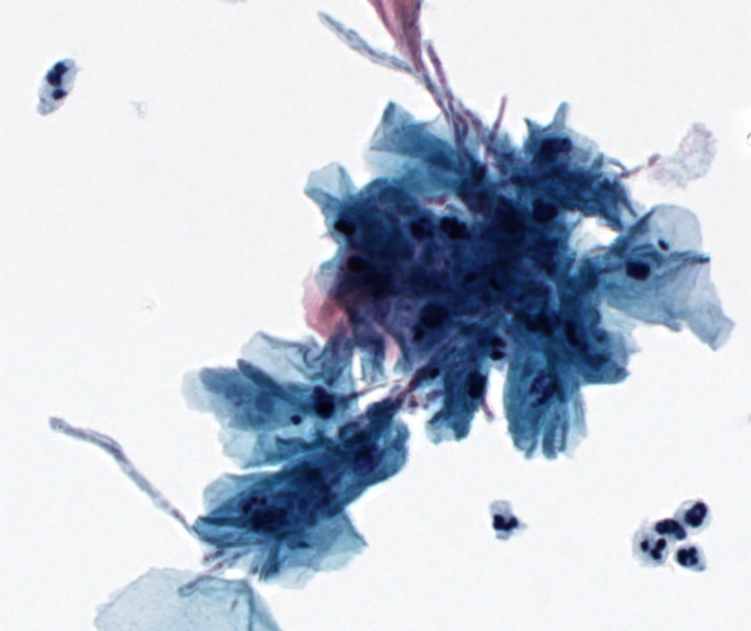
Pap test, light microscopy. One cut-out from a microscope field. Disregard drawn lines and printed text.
The finding here is fungal organisms morphologically consistent with Candida spp.